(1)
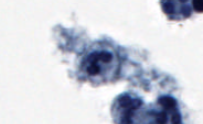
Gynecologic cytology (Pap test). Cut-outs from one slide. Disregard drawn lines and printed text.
The finding here is neutrophil(s).
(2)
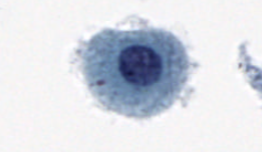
Squamous metaplasia.
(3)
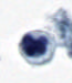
Neutrophil(s).
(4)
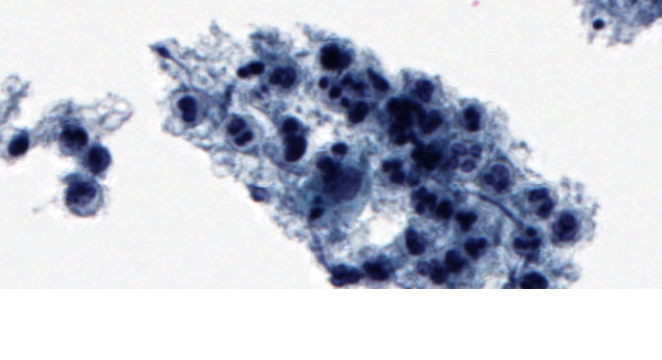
Read as neutrophil(s).